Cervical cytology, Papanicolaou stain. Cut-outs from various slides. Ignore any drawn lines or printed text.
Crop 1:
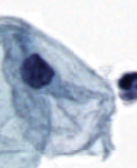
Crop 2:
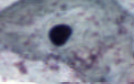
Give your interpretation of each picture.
Crop 1: intermediate squamous cell(s)
Crop 2: superficial squamous cell(s)